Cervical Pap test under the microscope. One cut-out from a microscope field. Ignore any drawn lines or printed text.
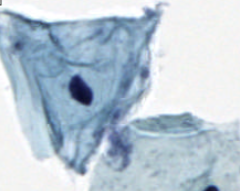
Intermediate squamous cell(s). Category: normal cellular component.